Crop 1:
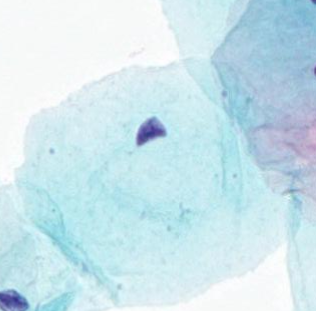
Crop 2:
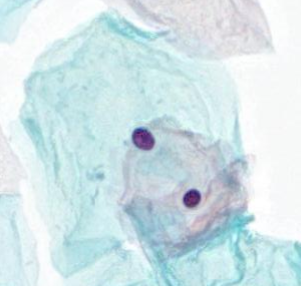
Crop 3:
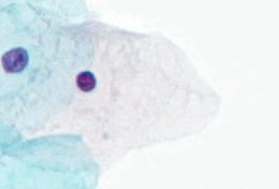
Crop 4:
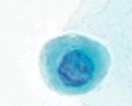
Pap test, light microscopy.
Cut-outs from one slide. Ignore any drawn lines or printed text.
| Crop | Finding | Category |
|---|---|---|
| 1 | intermediate squamous cell(s) | normal cellular component |
| 2 | superficial squamous cell(s) | normal cellular component |
| 3 | superficial squamous cell(s) | normal cellular component |
| 4 | squamous metaplasia | non-neoplastic finding |